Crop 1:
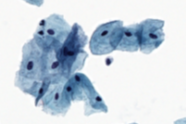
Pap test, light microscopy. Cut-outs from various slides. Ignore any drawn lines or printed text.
Interpretation: intermediate squamous cell(s).
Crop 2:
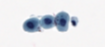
The finding here is basal cell(s).
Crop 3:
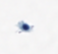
Histiocyte(s).
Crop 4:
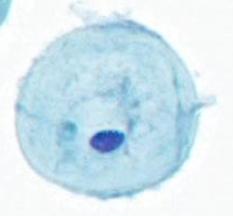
Intermediate squamous cell(s).
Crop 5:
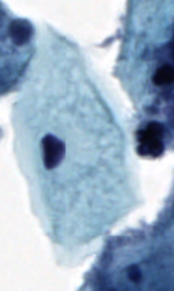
Seen here: superficial squamous cell(s) (category: normal cellular component).